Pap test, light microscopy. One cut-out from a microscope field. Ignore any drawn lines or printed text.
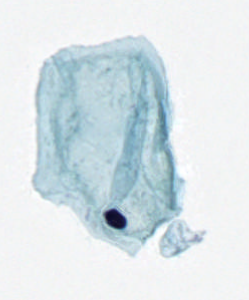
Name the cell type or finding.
This shows superficial squamous cell(s).